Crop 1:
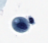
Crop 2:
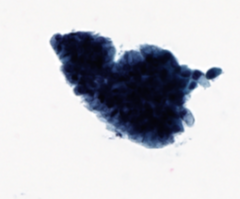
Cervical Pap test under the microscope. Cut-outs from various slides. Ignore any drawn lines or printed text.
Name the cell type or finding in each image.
Crop 1: parabasal cell(s)
Crop 2: atypical squamous cells, cannot exclude HSIL (ASC-H)